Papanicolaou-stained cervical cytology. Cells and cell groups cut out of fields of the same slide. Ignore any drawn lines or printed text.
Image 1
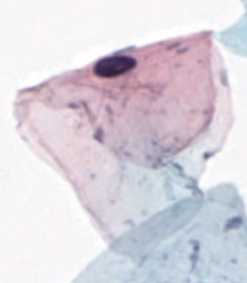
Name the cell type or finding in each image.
Superficial squamous cell(s).
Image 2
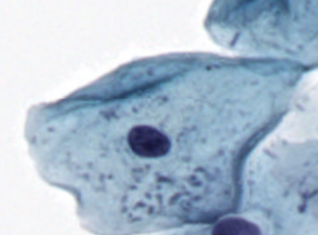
The finding here is intermediate squamous cell(s).
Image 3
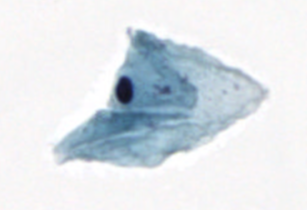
Superficial squamous cell(s).
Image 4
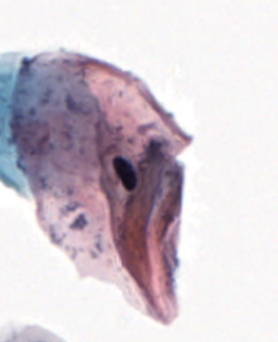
This shows superficial squamous cell(s).